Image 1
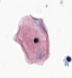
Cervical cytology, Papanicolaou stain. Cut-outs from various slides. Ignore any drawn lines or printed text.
Superficial squamous cell(s). Category: normal cellular component.
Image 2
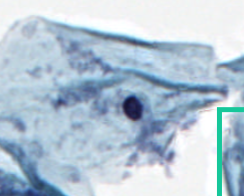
This shows superficial squamous cell(s).
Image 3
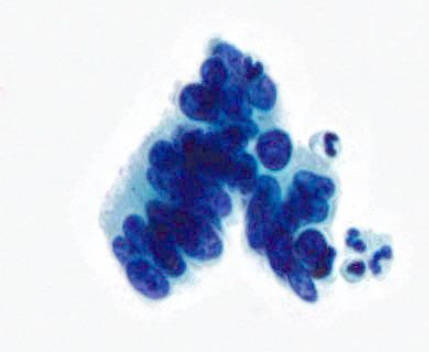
Atypical endocervical cells, favor neoplastic. Category: epithelial cell abnormality, glandular.
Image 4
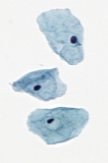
Seen here: intermediate squamous cell(s) (category: normal cellular component).
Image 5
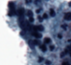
The finding here is atypical endometrial cells, not otherwise specified.
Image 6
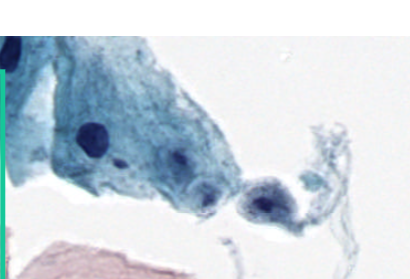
This shows Gardnerella vaginalis.
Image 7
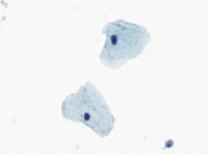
Superficial squamous cell(s). Category: normal cellular component.
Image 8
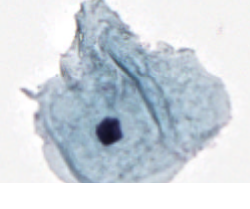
The finding here is superficial squamous cell(s).